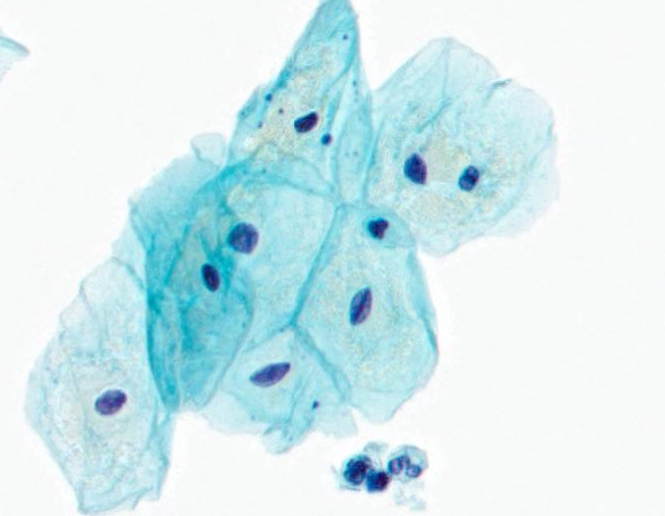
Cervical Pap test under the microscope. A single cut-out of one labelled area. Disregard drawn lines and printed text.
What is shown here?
Intermediate squamous cell(s). Category: normal cellular component.